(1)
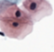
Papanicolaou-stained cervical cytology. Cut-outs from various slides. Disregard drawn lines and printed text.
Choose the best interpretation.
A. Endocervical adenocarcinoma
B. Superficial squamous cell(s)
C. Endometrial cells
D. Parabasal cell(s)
B. Superficial squamous cell(s)
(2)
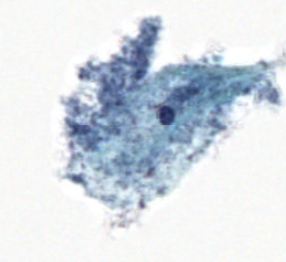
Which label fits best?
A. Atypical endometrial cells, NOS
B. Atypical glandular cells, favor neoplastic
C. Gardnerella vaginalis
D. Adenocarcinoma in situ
C. Gardnerella vaginalis
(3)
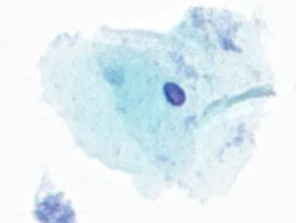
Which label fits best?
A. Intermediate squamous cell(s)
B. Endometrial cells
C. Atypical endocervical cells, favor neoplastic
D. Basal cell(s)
A. Intermediate squamous cell(s)